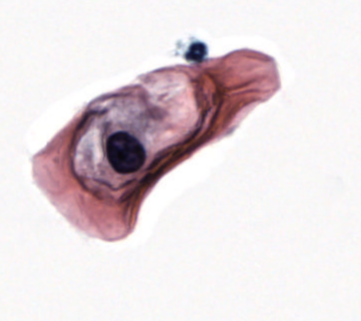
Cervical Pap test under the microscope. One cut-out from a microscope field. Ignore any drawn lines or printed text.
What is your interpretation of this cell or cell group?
Low-grade squamous intraepithelial lesion (LSIL).